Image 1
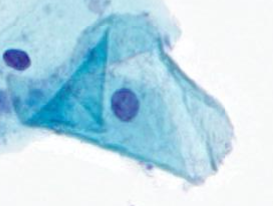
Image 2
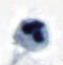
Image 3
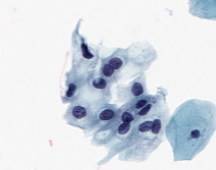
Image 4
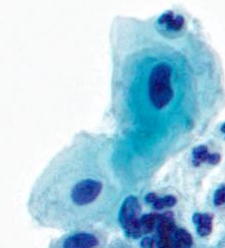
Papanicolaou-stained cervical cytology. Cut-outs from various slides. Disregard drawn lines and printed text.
Image 1: intermediate squamous cell(s)
Image 2: polymorphonuclear neutrophil(s)
Image 3: LSIL
Image 4: squamous metaplasia